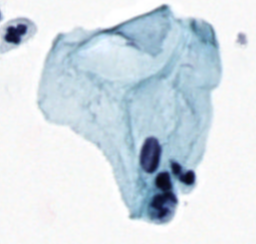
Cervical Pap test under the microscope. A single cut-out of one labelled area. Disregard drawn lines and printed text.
Intermediate squamous cell(s). Category: normal cellular component.